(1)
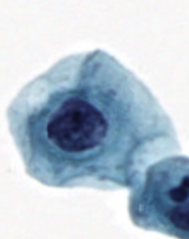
Papanicolaou-stained cervical cytology.
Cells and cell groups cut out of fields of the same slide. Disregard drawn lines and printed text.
Interpretation: low-grade squamous intraepithelial lesion (LSIL).
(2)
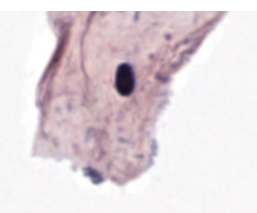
The finding here is superficial squamous cell(s).
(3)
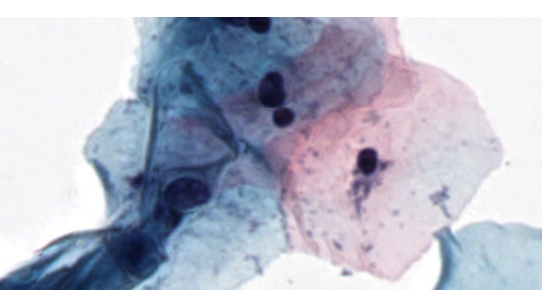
Read as superficial squamous cell(s).
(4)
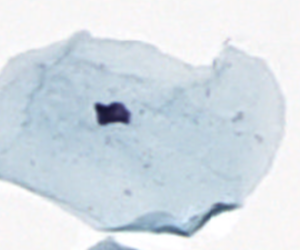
Superficial squamous cell(s). Category: normal cellular component.
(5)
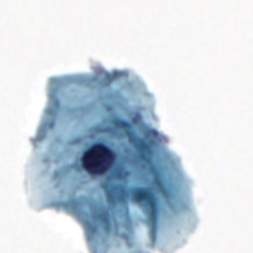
Seen here: superficial squamous cell(s) (category: normal cellular component).